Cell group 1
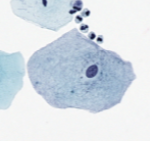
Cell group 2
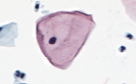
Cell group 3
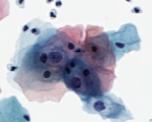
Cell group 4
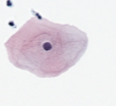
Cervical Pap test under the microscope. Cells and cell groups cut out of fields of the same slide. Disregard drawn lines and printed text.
Cell group 1: intermediate squamous cell(s)
Cell group 2: superficial squamous cell(s)
Cell group 3: LSIL
Cell group 4: superficial squamous cell(s)